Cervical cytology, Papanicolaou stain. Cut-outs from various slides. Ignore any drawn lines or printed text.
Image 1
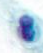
The finding here is polymorphonuclear neutrophil(s).
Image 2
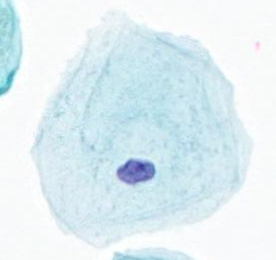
The finding here is intermediate squamous cell(s).
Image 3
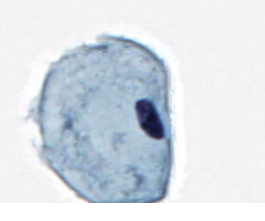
Interpretation: intermediate squamous cell(s).